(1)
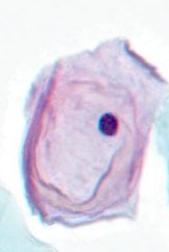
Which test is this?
Pap test, light microscopy.
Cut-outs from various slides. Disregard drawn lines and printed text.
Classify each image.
Seen here: superficial squamous cell(s) (category: normal cellular component).
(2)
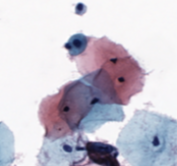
The finding here is superficial squamous cell(s).
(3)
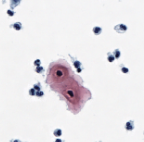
Read as squamous cell(s) with a perinuclear halo.
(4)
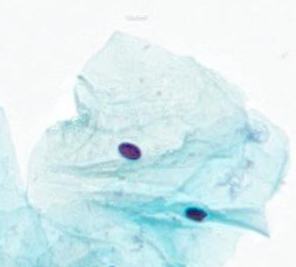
This shows superficial squamous cell(s).
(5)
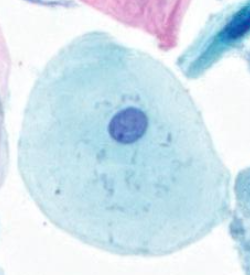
Intermediate squamous cell(s).
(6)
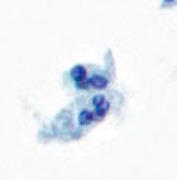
Polymorphonuclear neutrophil(s).
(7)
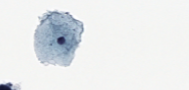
The finding here is superficial squamous cell(s).
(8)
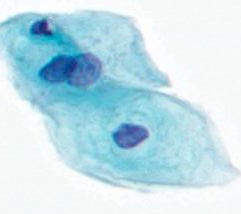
This shows intermediate squamous cell(s).